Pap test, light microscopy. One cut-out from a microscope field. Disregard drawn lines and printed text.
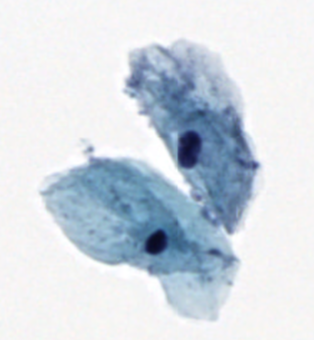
Finding: shift in flora suggestive of bacterial vaginosis
Category: organism